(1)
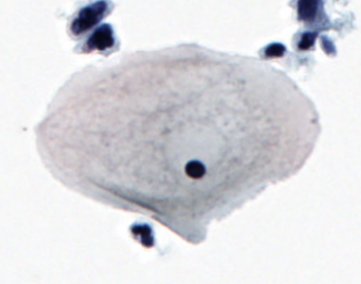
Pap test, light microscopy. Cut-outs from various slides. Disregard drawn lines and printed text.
Interpretation: superficial squamous cell(s).
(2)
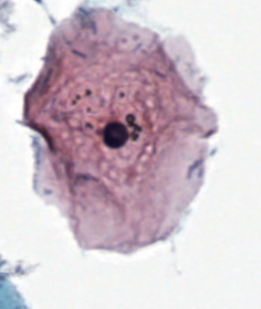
Interpretation: superficial squamous cell(s).
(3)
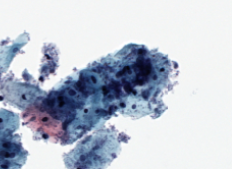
This shows Gardnerella vaginalis.
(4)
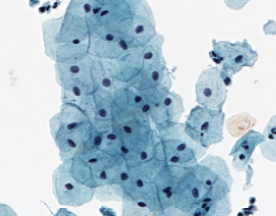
Seen here: intermediate squamous cell(s) (category: normal cellular component).
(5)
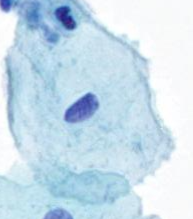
The finding here is intermediate squamous cell(s).